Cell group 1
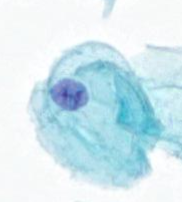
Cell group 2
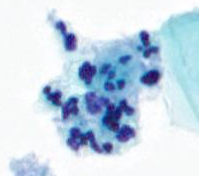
Pap test, light microscopy.
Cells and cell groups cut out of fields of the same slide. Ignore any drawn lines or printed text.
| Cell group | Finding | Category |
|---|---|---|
| 1 | intermediate squamous cell(s) | normal cellular component |
| 2 | polymorphonuclear neutrophil(s) | - |